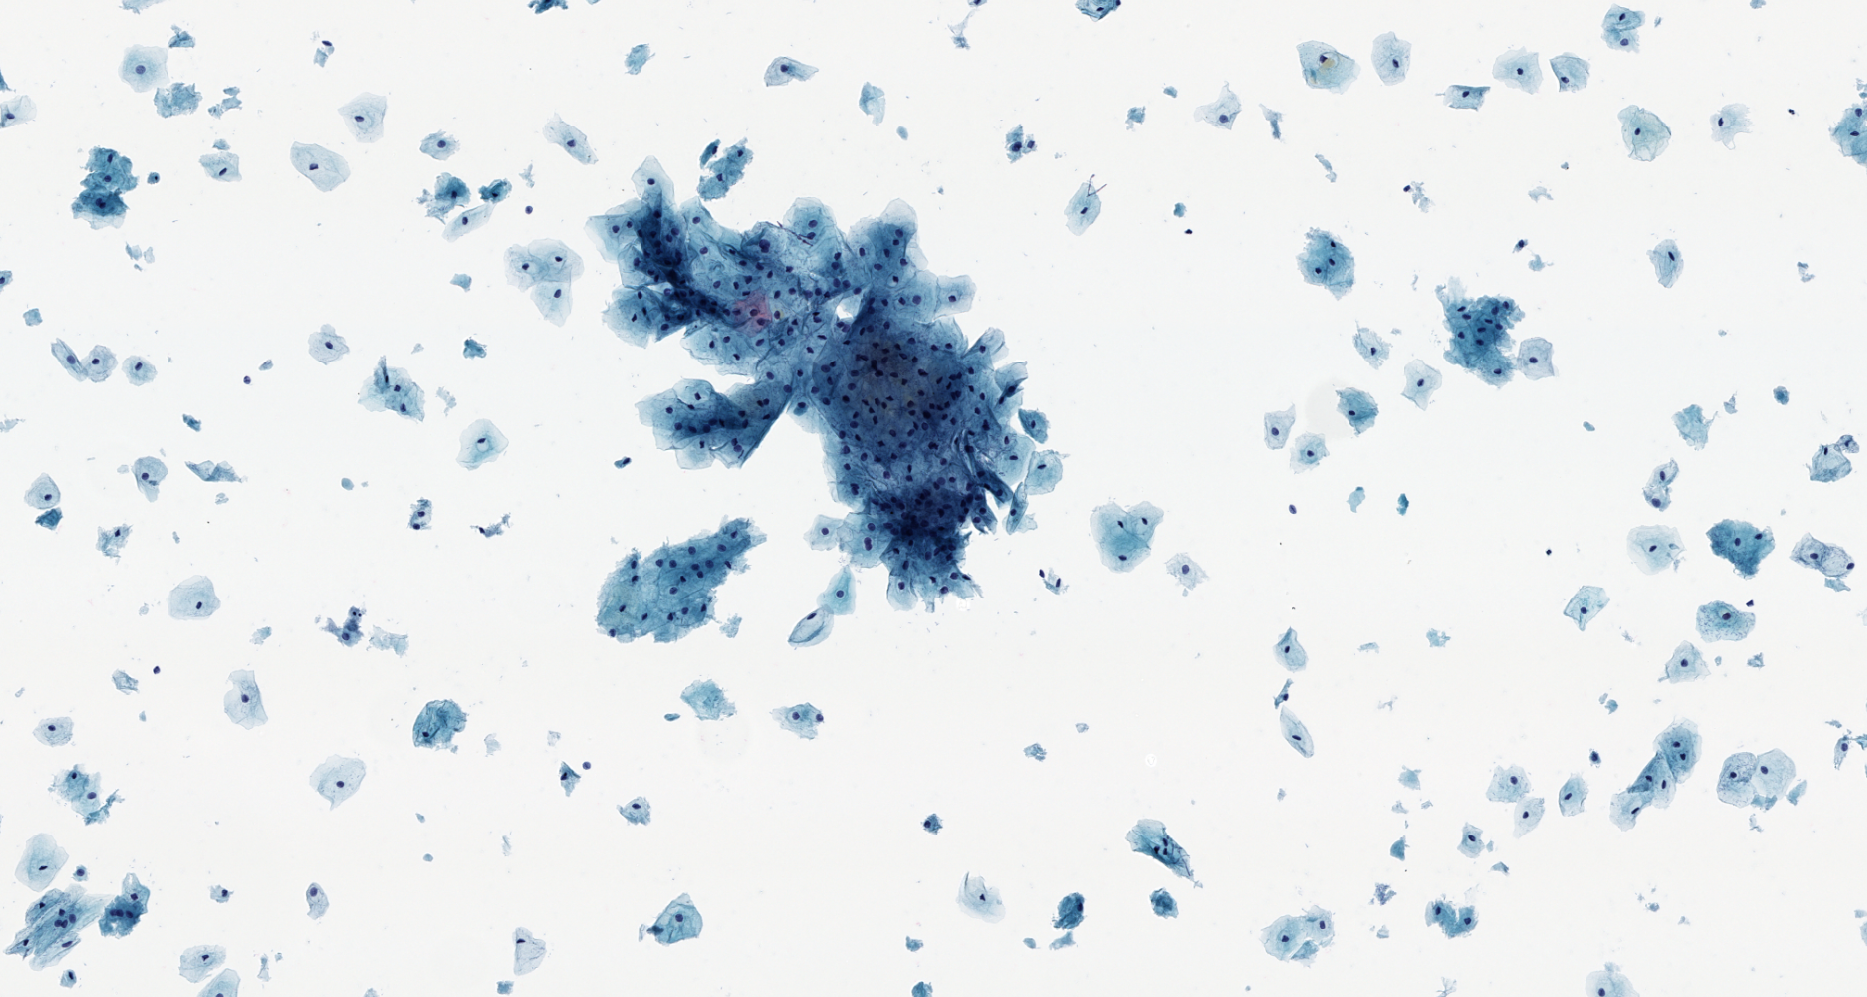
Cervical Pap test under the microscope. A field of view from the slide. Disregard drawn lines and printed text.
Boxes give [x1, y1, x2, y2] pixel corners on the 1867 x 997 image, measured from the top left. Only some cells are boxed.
- [484, 223, 611, 340]: superficial squamous cell(s)
- [1071, 452, 1238, 618]: superficial squamous cell(s)